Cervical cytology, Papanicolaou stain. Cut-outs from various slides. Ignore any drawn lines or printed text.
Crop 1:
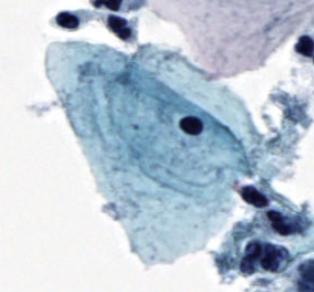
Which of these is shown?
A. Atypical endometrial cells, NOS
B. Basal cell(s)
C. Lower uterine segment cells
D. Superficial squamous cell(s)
D. Superficial squamous cell(s)
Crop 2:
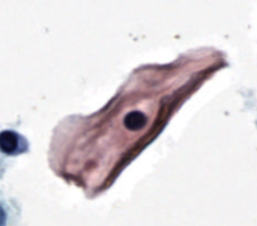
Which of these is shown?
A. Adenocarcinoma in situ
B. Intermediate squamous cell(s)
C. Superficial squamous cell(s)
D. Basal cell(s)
C. Superficial squamous cell(s)
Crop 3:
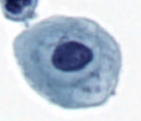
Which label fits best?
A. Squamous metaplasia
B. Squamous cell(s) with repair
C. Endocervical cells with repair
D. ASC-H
A. Squamous metaplasia